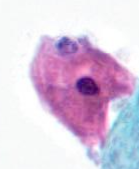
Pap test, light microscopy.
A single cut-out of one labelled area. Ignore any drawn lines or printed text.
Read as superficial squamous cell(s).